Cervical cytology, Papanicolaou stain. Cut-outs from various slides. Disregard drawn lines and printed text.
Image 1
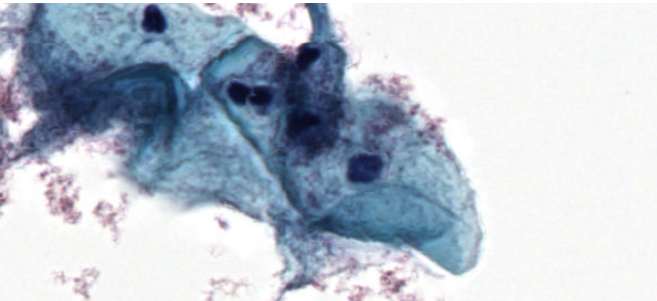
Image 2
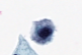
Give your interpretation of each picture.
Image 1: intermediate squamous cell(s)
Image 2: ASC-H